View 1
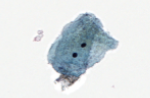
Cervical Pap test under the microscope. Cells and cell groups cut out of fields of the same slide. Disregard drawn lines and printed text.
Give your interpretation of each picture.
The finding here is superficial squamous cell(s).
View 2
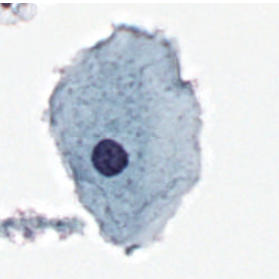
Interpretation: intermediate squamous cell(s).
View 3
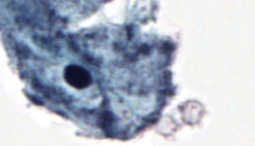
Seen here: Gardnerella vaginalis (category: organism).
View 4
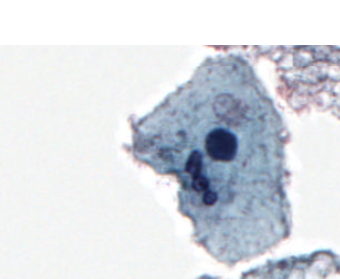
This shows intermediate squamous cell(s).
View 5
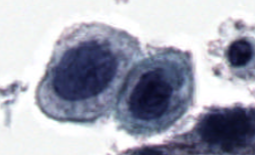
Read as ASC-H.
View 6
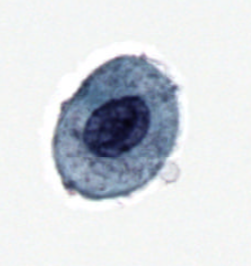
The finding here is ASC-H.
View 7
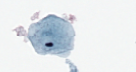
Superficial squamous cell(s).
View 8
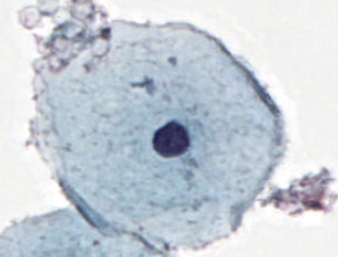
Read as intermediate squamous cell(s).